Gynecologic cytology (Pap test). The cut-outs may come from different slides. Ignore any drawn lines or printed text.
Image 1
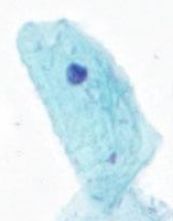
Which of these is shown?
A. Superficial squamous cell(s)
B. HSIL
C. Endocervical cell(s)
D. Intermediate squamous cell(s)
A. Superficial squamous cell(s)
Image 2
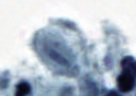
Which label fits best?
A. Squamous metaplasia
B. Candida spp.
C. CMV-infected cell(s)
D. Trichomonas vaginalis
D. Trichomonas vaginalis
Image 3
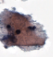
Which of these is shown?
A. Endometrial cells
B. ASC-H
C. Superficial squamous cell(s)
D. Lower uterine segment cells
C. Superficial squamous cell(s)